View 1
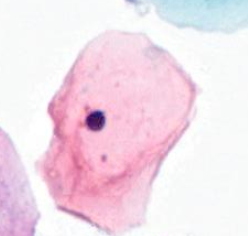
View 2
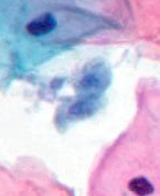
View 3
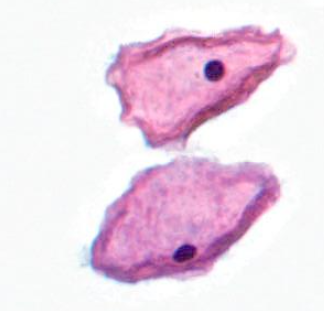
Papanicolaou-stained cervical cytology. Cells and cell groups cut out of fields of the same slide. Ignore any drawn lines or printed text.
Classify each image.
View 1: superficial squamous cell(s)
View 2: Trichomonas vaginalis
View 3: superficial squamous cell(s)